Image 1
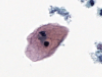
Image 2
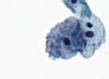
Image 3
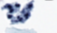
Pap test, light microscopy.
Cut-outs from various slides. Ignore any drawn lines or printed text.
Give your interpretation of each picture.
Image 1: superficial squamous cell(s)
Image 2: shift in flora suggestive of bacterial vaginosis
Image 3: polymorphonuclear neutrophil(s)